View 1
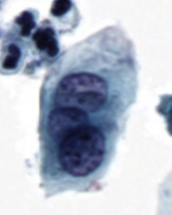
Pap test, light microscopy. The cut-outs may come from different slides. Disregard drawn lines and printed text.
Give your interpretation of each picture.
Seen here: ASC-H (category: epithelial cell abnormality, squamous).
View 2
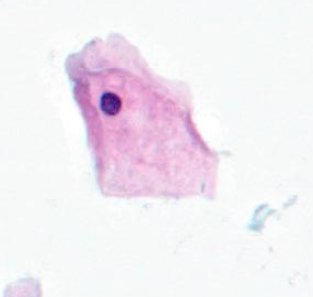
Interpretation: superficial squamous cell(s).
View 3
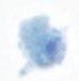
Trichomonas vaginalis.